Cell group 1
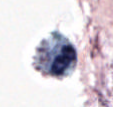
Pap test, light microscopy.
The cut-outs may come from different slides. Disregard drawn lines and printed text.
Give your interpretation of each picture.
Neutrophil(s).
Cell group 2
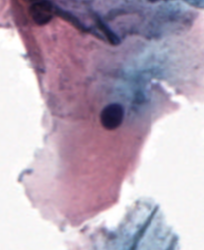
Superficial squamous cell(s). Category: normal cellular component.
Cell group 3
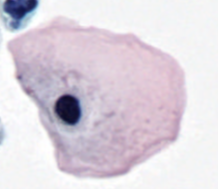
Seen here: superficial squamous cell(s) (category: normal cellular component).
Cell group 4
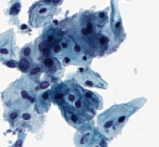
This shows low-grade squamous intraepithelial lesion (LSIL).
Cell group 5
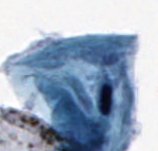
The finding here is intermediate squamous cell(s).
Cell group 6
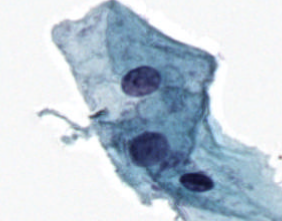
Intermediate squamous cell(s).
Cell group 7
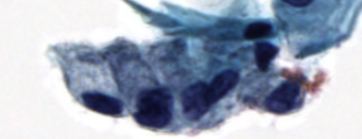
Endocervical cell(s). Category: normal cellular component.
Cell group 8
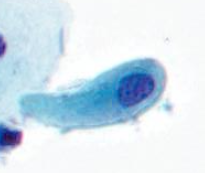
Squamous metaplasia. Category: non-neoplastic finding.